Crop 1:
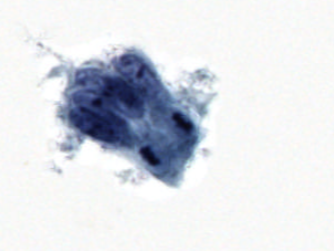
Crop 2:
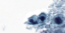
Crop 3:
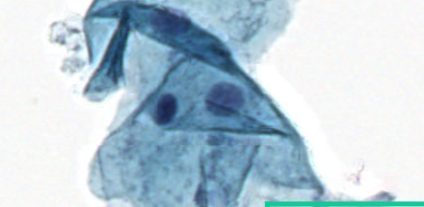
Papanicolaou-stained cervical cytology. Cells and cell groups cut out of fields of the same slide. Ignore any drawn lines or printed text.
{"crop_1": "atypical glandular cells, favor neoplastic", "crop_2": "neutrophil(s)", "crop_3": "intermediate squamous cell(s)"}